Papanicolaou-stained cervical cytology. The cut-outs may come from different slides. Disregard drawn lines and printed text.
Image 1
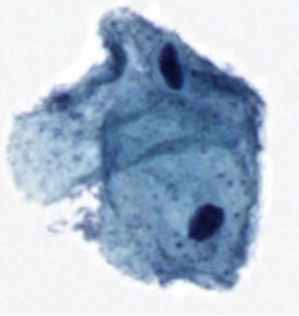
Interpretation: intermediate squamous cell(s).
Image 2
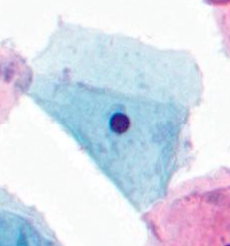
The finding here is superficial squamous cell(s).
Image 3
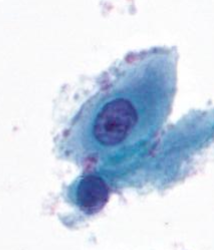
This shows ASC-H.
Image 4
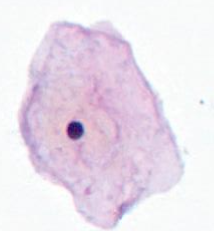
Read as superficial squamous cell(s).
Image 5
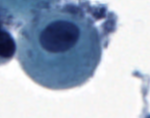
Interpretation: parabasal cell(s).
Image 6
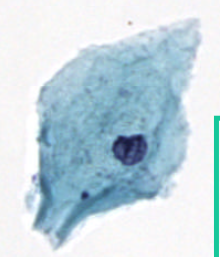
Interpretation: intermediate squamous cell(s).